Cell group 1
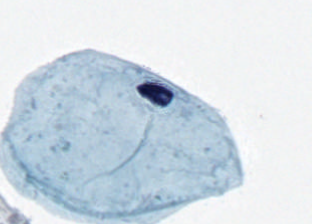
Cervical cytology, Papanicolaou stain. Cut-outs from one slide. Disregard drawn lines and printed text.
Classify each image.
Superficial squamous cell(s). Category: normal cellular component.
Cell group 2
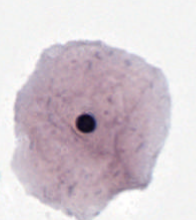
The finding here is superficial squamous cell(s).
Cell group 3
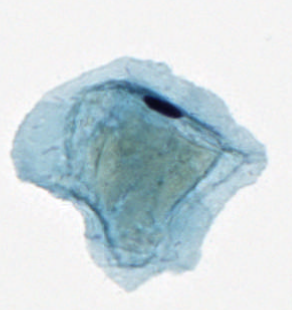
This shows superficial squamous cell(s).
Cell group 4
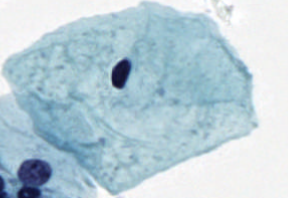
Superficial squamous cell(s).
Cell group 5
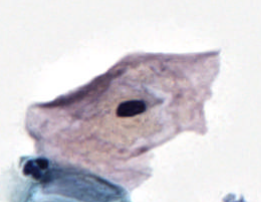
Superficial squamous cell(s).
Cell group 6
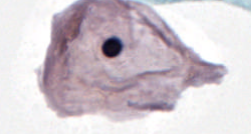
Superficial squamous cell(s).